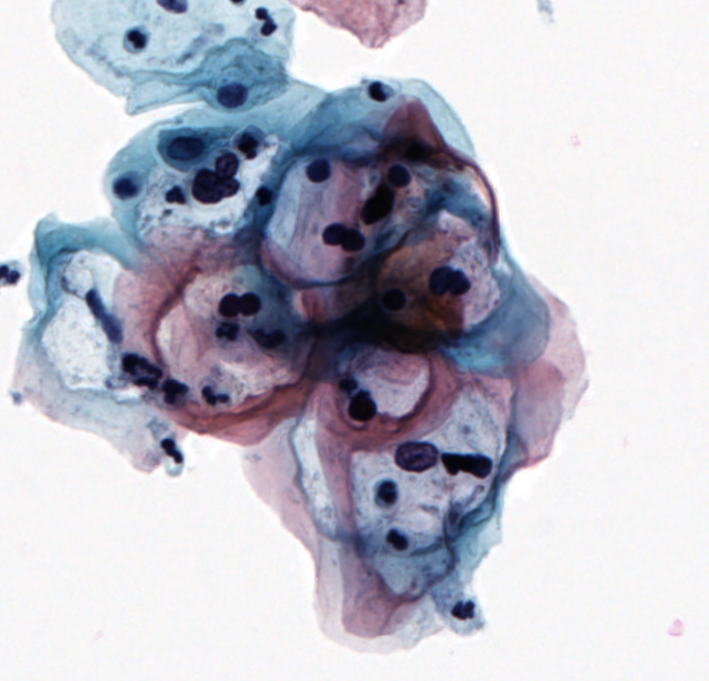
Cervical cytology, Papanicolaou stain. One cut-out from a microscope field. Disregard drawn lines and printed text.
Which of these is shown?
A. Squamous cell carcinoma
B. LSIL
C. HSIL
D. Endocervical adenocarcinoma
B. LSIL